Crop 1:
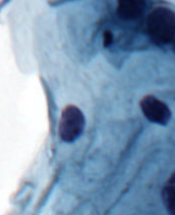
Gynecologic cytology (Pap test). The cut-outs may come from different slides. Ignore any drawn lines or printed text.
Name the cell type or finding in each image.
The finding here is intermediate squamous cell(s).
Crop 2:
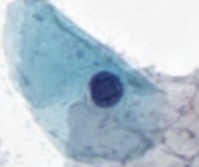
Read as intermediate squamous cell(s).
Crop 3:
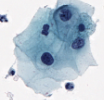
The finding here is ASC-US.
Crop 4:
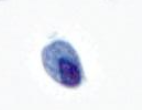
Read as histiocyte(s).
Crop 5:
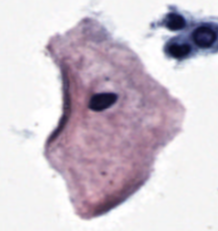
Superficial squamous cell(s).